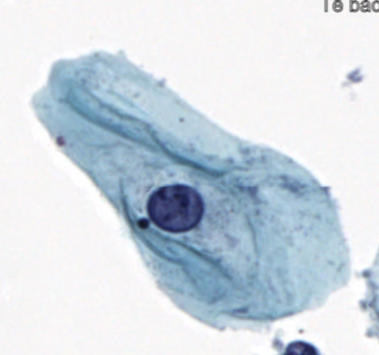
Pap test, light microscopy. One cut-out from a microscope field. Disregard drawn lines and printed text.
Seen here: intermediate squamous cell(s) (category: normal cellular component).